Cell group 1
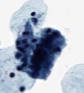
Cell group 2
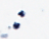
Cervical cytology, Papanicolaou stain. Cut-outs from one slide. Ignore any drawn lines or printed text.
Cell group 1: endocervical cell(s)
Cell group 2: polymorphonuclear neutrophil(s)